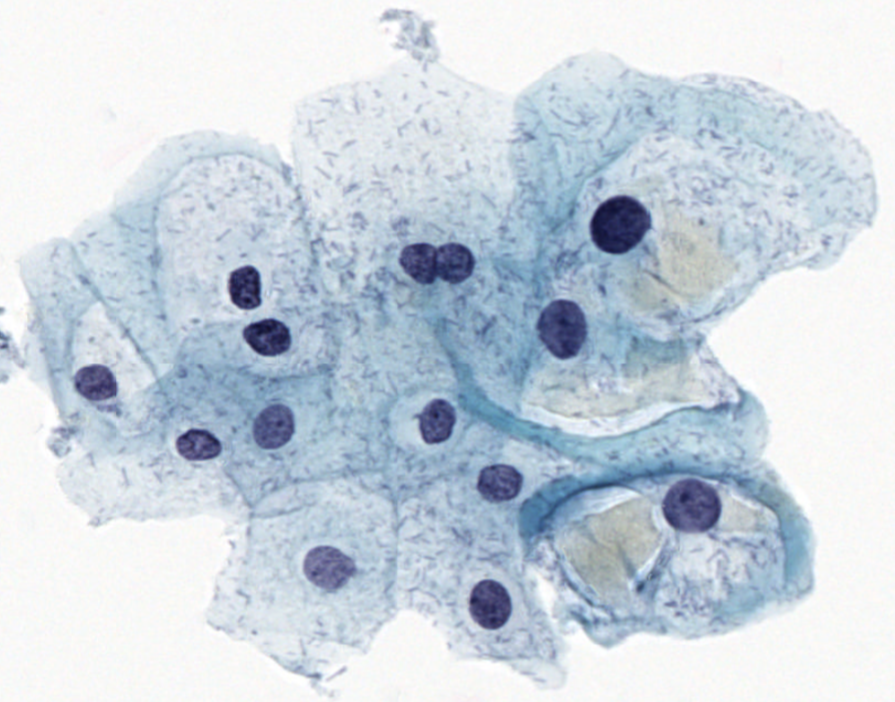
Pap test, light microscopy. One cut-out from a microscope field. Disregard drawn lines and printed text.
{"finding": "squamous cell(s) with a perinuclear halo"}